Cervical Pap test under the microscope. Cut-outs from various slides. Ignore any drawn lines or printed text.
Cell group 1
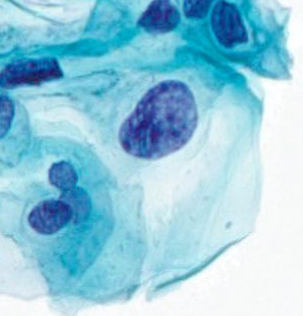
{"finding": "LSIL", "category": "epithelial cell abnormality, squamous"}
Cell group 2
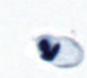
{"finding": "neutrophil(s)"}
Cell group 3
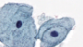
{"finding": "intermediate squamous cell(s)", "category": "normal cellular component"}